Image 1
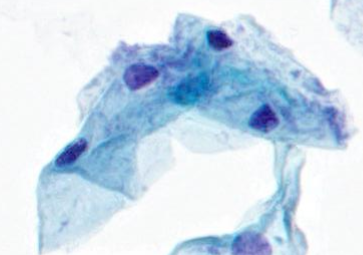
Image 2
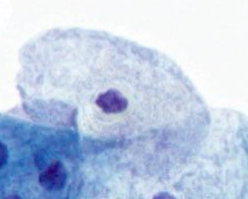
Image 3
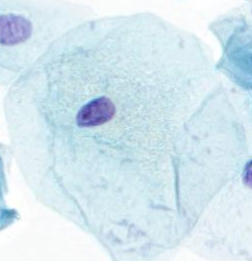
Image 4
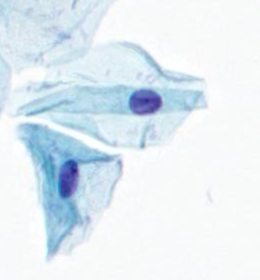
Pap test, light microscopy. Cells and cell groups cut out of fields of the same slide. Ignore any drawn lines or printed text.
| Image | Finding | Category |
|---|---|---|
| 1 | LSIL | epithelial cell abnormality, squamous |
| 2 | LSIL | epithelial cell abnormality, squamous |
| 3 | atypical squamous cells of undetermined significance (ASC-US) | epithelial cell abnormality, squamous |
| 4 | LSIL | epithelial cell abnormality, squamous |